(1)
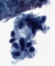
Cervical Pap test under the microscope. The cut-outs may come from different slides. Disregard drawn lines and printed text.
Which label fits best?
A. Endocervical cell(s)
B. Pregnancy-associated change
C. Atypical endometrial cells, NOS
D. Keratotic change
A. Endocervical cell(s)
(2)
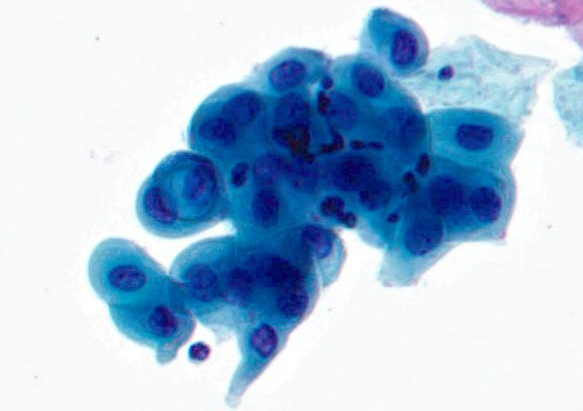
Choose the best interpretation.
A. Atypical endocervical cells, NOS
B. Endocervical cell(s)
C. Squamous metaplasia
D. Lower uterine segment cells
C. Squamous metaplasia
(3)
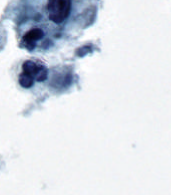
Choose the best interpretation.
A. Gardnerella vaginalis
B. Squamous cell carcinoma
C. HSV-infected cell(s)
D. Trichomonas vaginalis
D. Trichomonas vaginalis